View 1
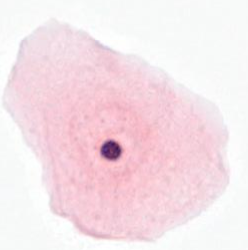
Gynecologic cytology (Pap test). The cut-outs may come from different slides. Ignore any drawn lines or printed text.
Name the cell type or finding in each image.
This shows superficial squamous cell(s).
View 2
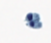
Read as endocervical cell(s).
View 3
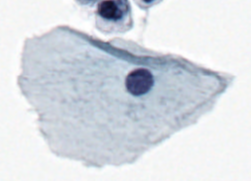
Read as intermediate squamous cell(s).